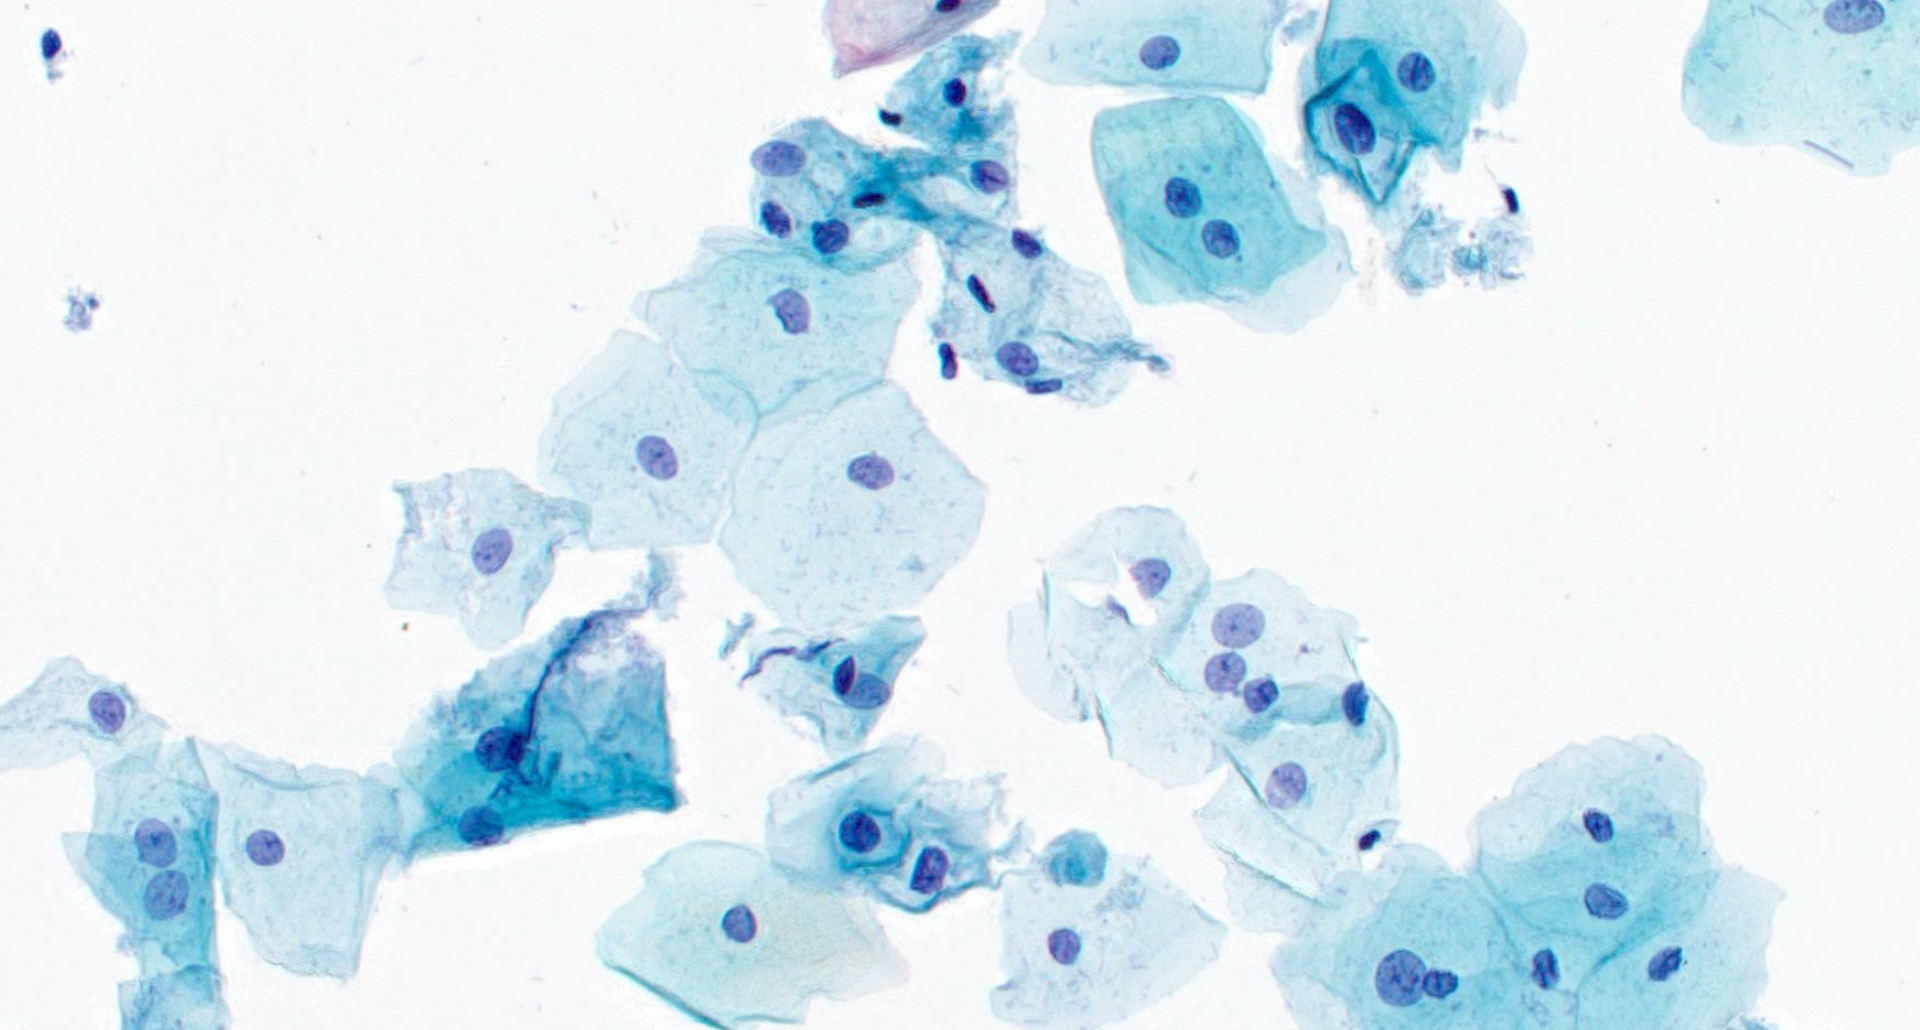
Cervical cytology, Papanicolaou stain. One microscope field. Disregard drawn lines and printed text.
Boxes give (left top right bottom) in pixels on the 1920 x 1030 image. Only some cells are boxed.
- (2 647 422 1028): intermediate squamous cell(s)
- (356 451 586 654): intermediate squamous cell(s)
- (383 45 1144 744): intermediate squamous cell(s)
- (586 825 927 1030): intermediate squamous cell(s)
- (713 703 1049 929): ASC-US
- (997 478 1464 940): intermediate squamous cell(s)
- (1072 78 1383 354): ASC-US